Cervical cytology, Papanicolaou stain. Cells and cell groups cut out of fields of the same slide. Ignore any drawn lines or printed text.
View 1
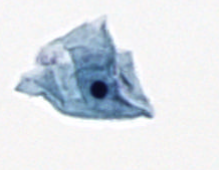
Superficial squamous cell(s).
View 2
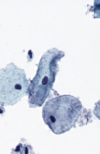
Shift in flora suggestive of bacterial vaginosis.